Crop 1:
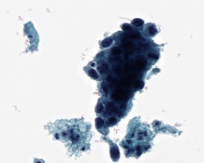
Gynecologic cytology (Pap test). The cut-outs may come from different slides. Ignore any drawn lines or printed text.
Finding: high-grade squamous intraepithelial lesion (HSIL)
Category: epithelial cell abnormality, squamous
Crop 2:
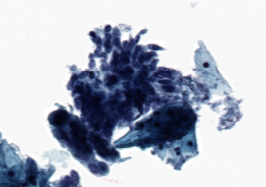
Finding: atypical endocervical cells, favor neoplastic
Category: epithelial cell abnormality, glandular
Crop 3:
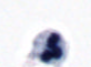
Finding: polymorphonuclear neutrophil(s)